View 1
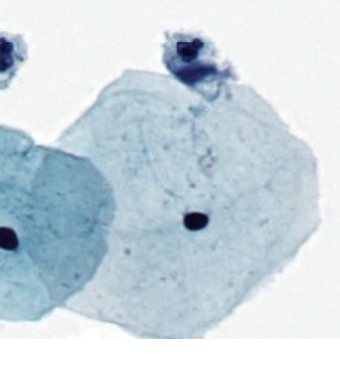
Gynecologic cytology (Pap test).
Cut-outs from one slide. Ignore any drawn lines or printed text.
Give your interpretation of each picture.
Interpretation: superficial squamous cell(s).
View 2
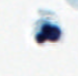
This shows polymorphonuclear neutrophil(s).
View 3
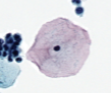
Superficial squamous cell(s). Category: normal cellular component.
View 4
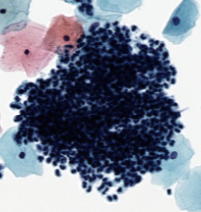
Interpretation: polymorphonuclear neutrophil(s).
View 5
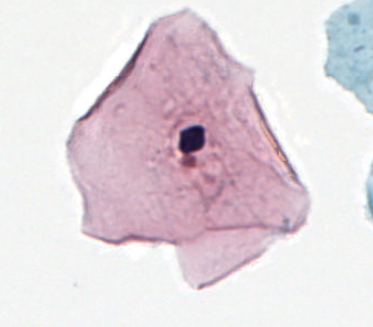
Superficial squamous cell(s). Category: normal cellular component.
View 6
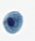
This shows squamous metaplasia.
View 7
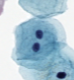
This shows intermediate squamous cell(s).
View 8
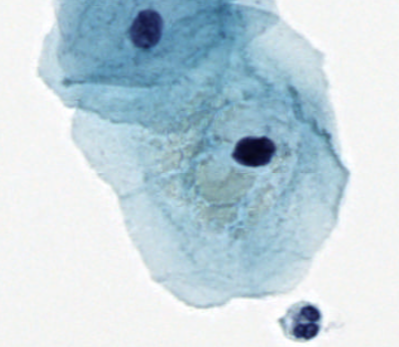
Interpretation: intermediate squamous cell(s).